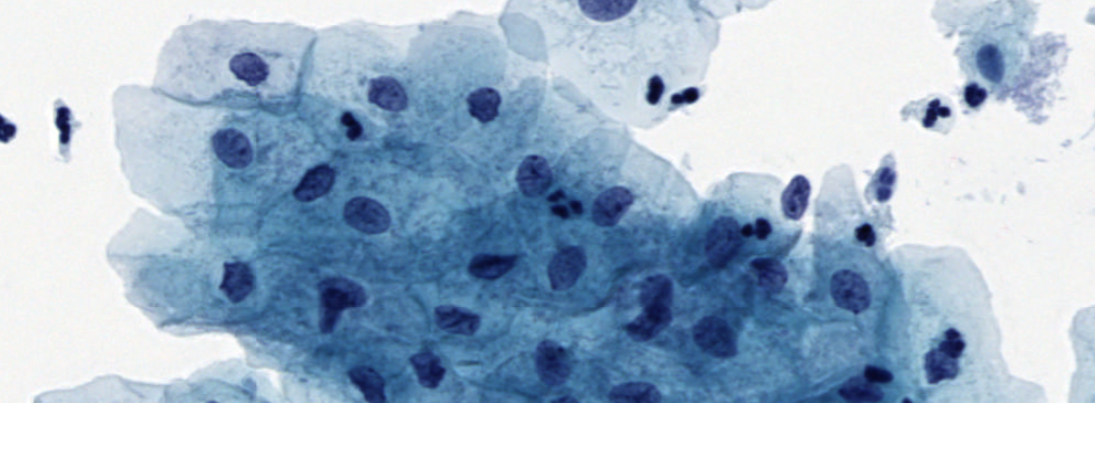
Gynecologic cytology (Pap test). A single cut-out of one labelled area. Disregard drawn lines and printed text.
This shows intermediate squamous cell(s).